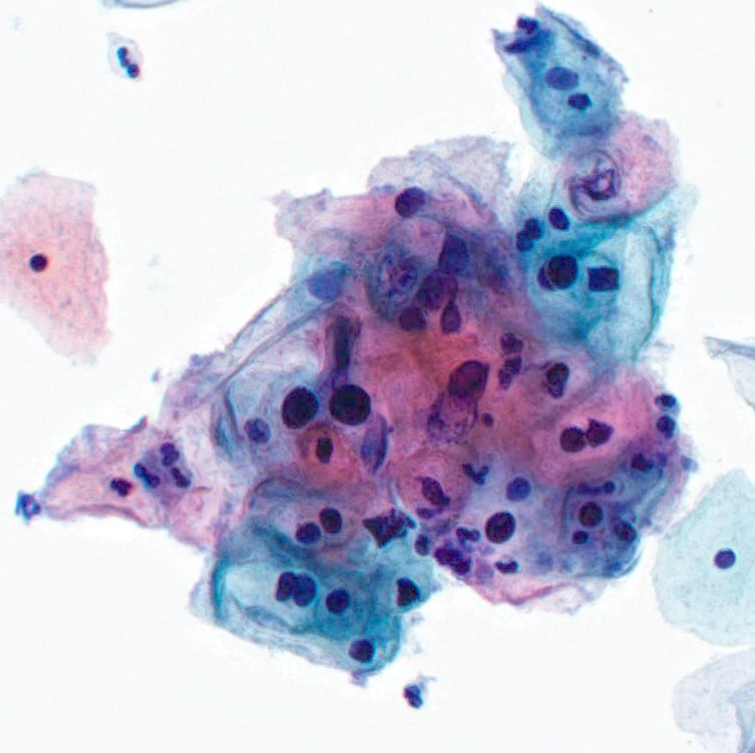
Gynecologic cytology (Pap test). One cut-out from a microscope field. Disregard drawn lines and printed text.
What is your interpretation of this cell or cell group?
Low-grade squamous intraepithelial lesion (LSIL). Category: epithelial cell abnormality, squamous.